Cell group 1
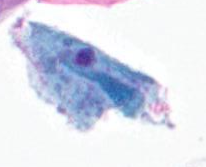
Pap test, light microscopy.
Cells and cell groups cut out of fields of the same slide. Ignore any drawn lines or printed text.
Finding: Gardnerella vaginalis
Category: organism
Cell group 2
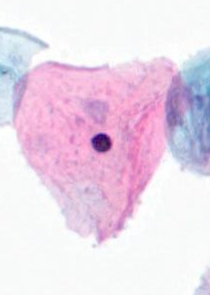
Finding: superficial squamous cell(s)
Category: normal cellular component